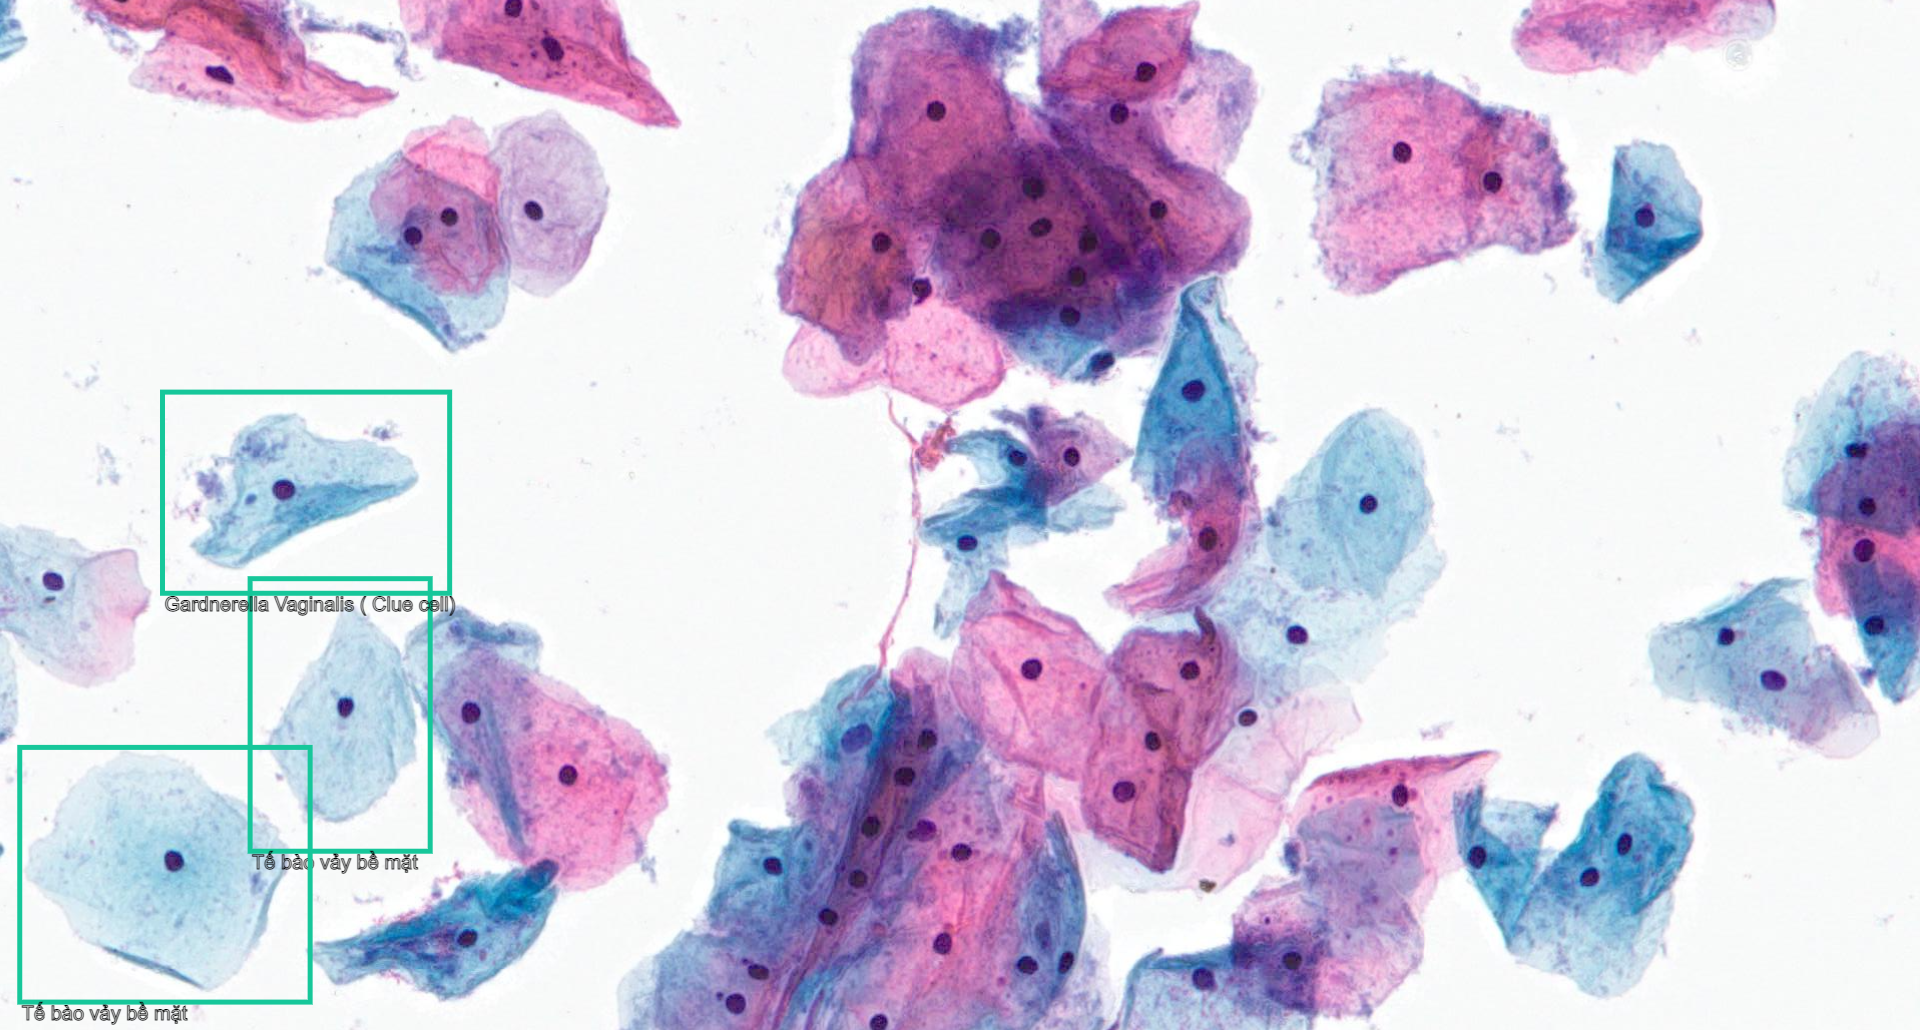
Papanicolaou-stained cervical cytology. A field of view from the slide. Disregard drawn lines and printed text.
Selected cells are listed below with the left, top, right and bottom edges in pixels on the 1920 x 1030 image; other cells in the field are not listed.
1. Superficial squamous cell(s): left=20, top=747, right=310, bottom=1002
2. Shift in flora suggestive of bacterial vaginosis: left=163, top=392, right=450, bottom=593
3. Superficial squamous cell(s): left=250, top=579, right=430, bottom=851
4. Superficial squamous cell(s): left=466, top=95, right=618, bottom=348
5. Shift in flora suggestive of bacterial vaginosis: left=1293, top=47, right=1587, bottom=330